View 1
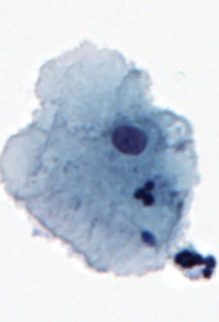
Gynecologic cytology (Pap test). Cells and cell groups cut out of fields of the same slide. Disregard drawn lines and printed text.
The finding here is intermediate squamous cell(s).
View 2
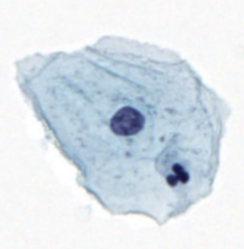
Interpretation: intermediate squamous cell(s).
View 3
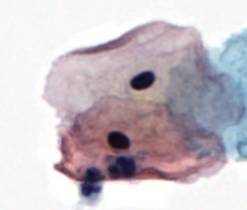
This shows superficial squamous cell(s).